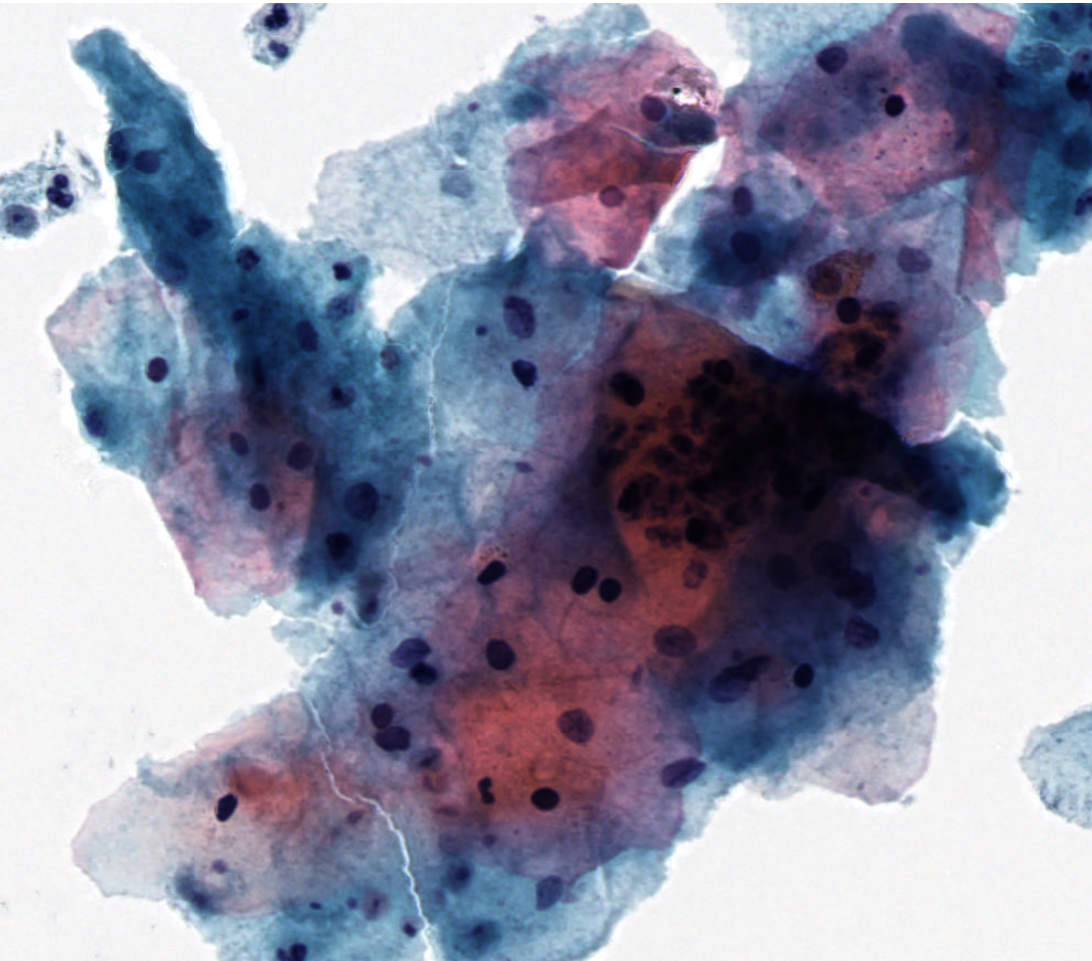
Gynecologic cytology (Pap test).
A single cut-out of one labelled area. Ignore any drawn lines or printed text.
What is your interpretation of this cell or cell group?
Seen here: Gardnerella vaginalis (category: organism).